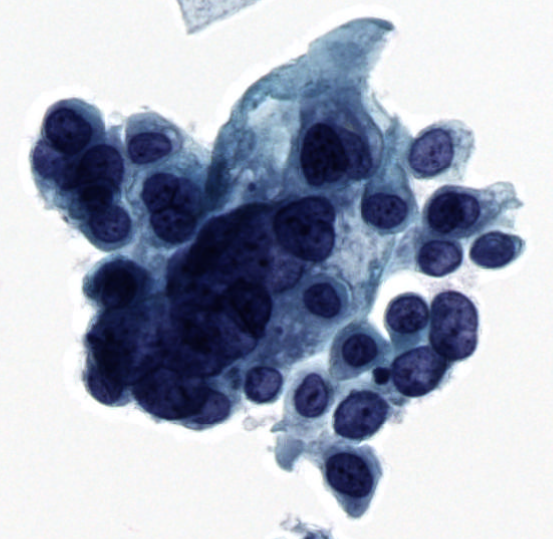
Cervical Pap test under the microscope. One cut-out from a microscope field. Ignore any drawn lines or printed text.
Finding: high-grade squamous intraepithelial lesion (HSIL)
Category: epithelial cell abnormality, squamous